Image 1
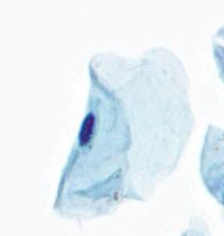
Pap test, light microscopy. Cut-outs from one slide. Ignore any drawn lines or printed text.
{"finding": "superficial squamous cell(s)", "category": "normal cellular component"}
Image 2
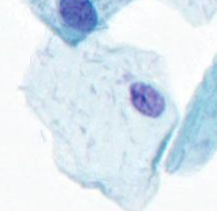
{"finding": "LSIL", "category": "epithelial cell abnormality, squamous"}
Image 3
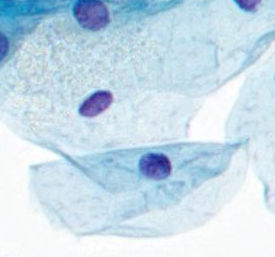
{"finding": "ASC-US", "category": "epithelial cell abnormality, squamous"}
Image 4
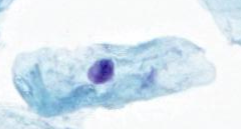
{"finding": "ASC-US", "category": "epithelial cell abnormality, squamous"}
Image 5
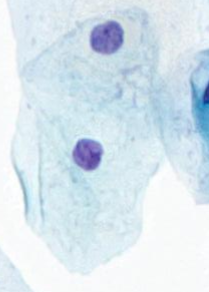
{"finding": "ASC-US", "category": "epithelial cell abnormality, squamous"}